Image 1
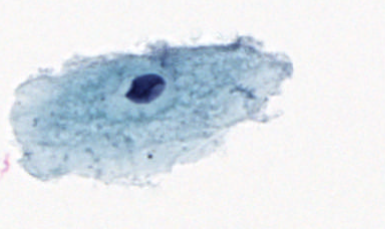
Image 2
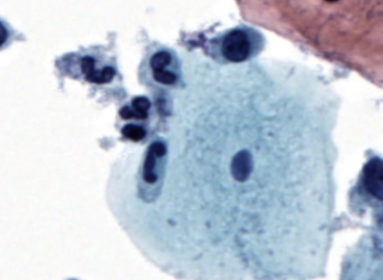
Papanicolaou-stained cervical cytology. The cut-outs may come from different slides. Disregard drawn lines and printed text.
Image 1: intermediate squamous cell(s)
Image 2: superficial squamous cell(s)